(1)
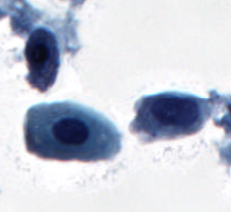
Papanicolaou-stained cervical cytology.
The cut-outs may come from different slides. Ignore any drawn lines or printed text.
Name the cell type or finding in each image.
This shows parabasal cell(s).
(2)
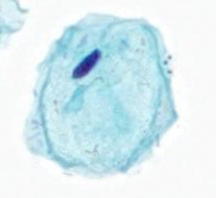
Superficial squamous cell(s).
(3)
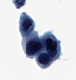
This shows HSIL.
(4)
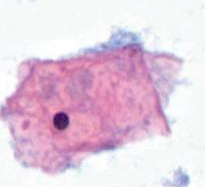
Superficial squamous cell(s).